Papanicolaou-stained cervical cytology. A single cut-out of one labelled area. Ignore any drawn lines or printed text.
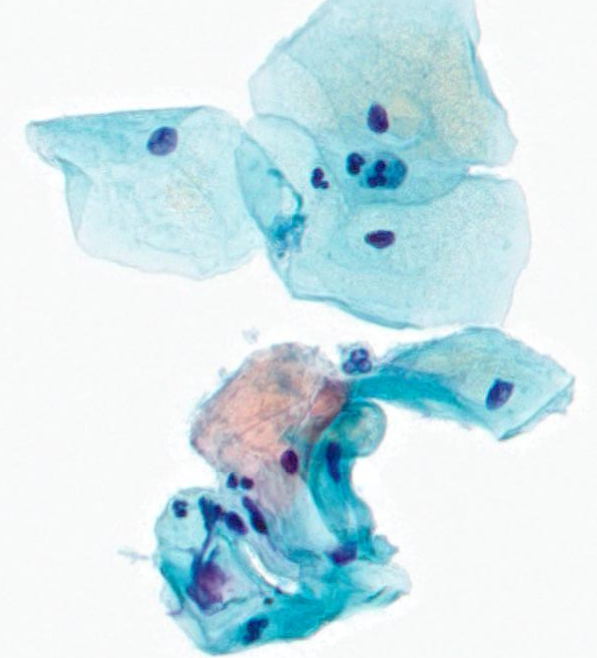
Intermediate squamous cell(s). Category: normal cellular component.